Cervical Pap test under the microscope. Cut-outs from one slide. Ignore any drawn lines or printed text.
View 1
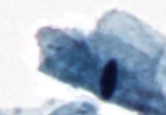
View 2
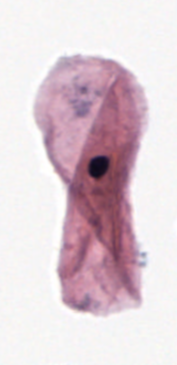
View 1: intermediate squamous cell(s)
View 2: superficial squamous cell(s)